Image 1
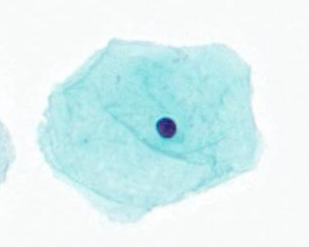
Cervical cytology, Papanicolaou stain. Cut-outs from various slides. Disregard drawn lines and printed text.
Interpretation: superficial squamous cell(s).
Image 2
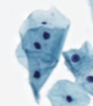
Intermediate squamous cell(s).
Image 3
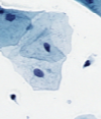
Read as intermediate squamous cell(s).
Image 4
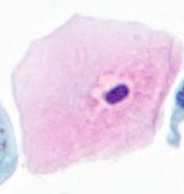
This shows squamous cell(s) with a perinuclear halo.
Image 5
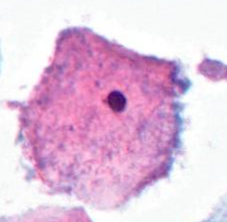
Superficial squamous cell(s).
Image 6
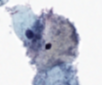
Seen here: Gardnerella vaginalis (shift in flora suggestive of bacterial vaginosis) (category: organism).
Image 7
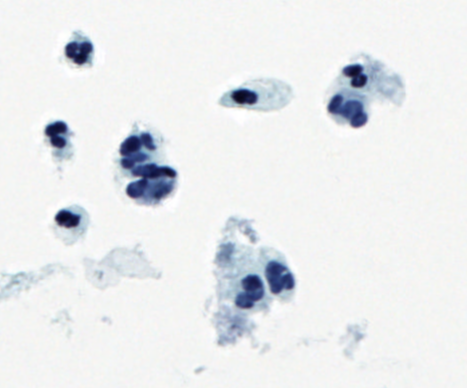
Read as polymorphonuclear neutrophil(s).
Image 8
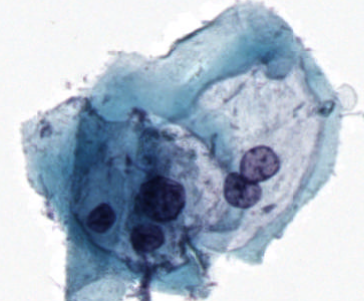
LSIL.